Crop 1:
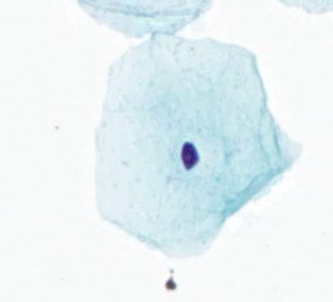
Cervical cytology, Papanicolaou stain.
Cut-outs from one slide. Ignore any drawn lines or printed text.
The finding here is superficial squamous cell(s).
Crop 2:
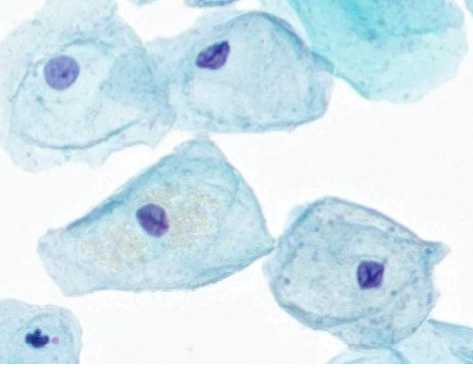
Seen here: intermediate squamous cell(s) (category: normal cellular component).
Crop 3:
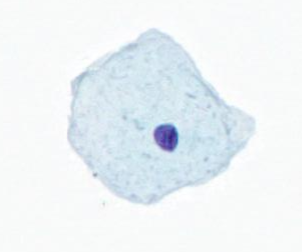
This shows intermediate squamous cell(s).
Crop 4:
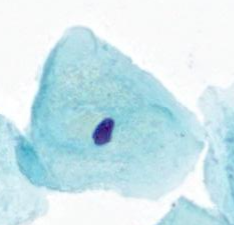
Read as superficial squamous cell(s).
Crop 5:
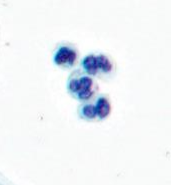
Polymorphonuclear neutrophil(s).
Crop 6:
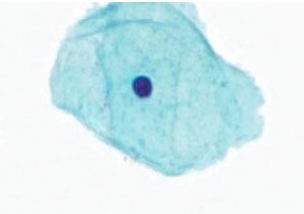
This shows superficial squamous cell(s).